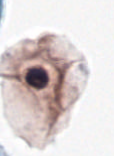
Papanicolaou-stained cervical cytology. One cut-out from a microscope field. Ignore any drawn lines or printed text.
Finding: superficial squamous cell(s)
Category: normal cellular component